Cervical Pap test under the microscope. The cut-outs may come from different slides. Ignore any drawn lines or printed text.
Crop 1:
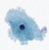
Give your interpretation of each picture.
Intermediate squamous cell(s).
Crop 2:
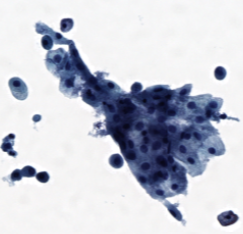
Parabasal cell(s). Category: normal cellular component.
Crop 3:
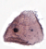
Superficial squamous cell(s).
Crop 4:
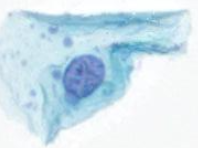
Read as intermediate squamous cell(s).
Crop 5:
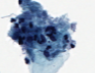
Interpretation: polymorphonuclear neutrophil(s).
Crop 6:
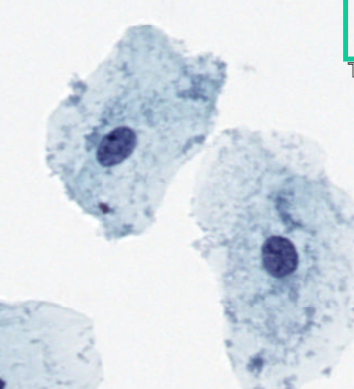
Seen here: intermediate squamous cell(s) (category: normal cellular component).